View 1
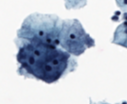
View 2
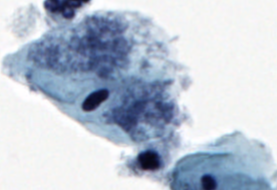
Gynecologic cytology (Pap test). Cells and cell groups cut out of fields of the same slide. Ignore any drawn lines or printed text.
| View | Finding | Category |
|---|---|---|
| 1 | shift in flora suggestive of bacterial vaginosis | organism |
| 2 | shift in flora suggestive of bacterial vaginosis | organism |